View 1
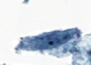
Cervical Pap test under the microscope.
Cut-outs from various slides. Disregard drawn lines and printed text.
Interpretation: Gardnerella vaginalis (shift in flora suggestive of bacterial vaginosis).
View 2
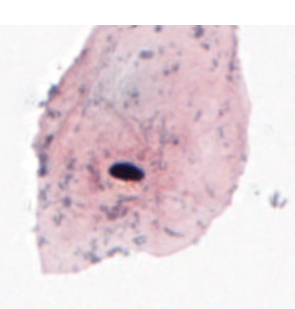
Superficial squamous cell(s). Category: normal cellular component.
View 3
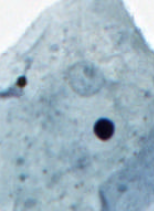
Interpretation: superficial squamous cell(s).
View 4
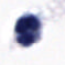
Read as neutrophil(s).